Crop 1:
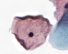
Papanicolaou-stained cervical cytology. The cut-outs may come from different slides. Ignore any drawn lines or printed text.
{"finding": "superficial squamous cell(s)", "category": "normal cellular component"}
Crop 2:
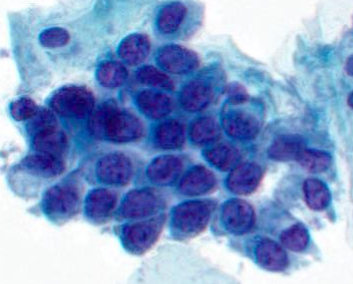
{"finding": "endocervical cell(s)", "category": "normal cellular component"}
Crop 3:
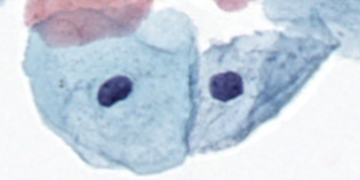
{"finding": "intermediate squamous cell(s)", "category": "normal cellular component"}
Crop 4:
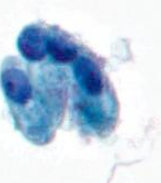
{"finding": "endocervical cell(s)", "category": "normal cellular component"}
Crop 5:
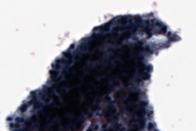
{"finding": "neutrophil(s)"}